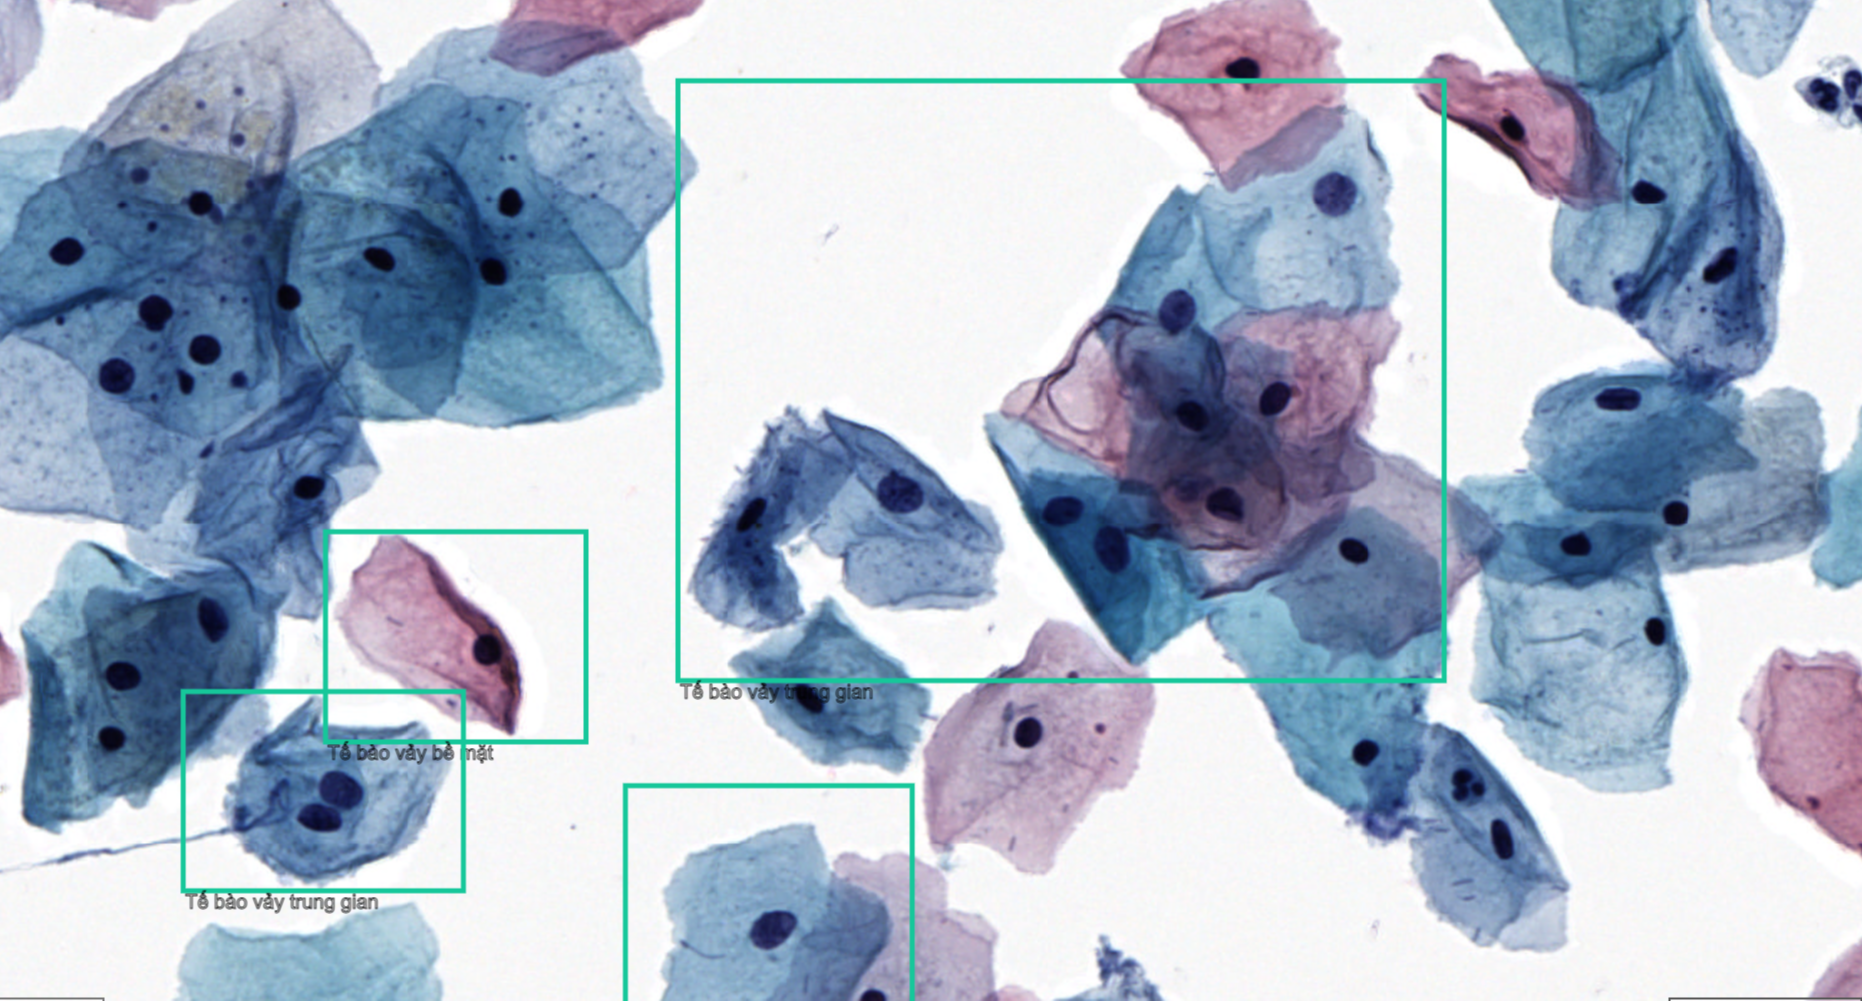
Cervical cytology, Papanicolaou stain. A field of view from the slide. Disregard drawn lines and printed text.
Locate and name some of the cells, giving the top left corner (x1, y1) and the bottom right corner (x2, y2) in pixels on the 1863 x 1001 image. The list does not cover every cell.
- x1=184, y1=692, x2=464, y2=891: atypical squamous cells of undetermined significance (ASC-US)
- x1=626, y1=786, x2=913, y2=1001: intermediate squamous cell(s)
- x1=678, y1=81, x2=1445, y2=681: intermediate squamous cell(s)
- x1=1464, y1=298, x2=1839, y2=804: superficial squamous cell(s)